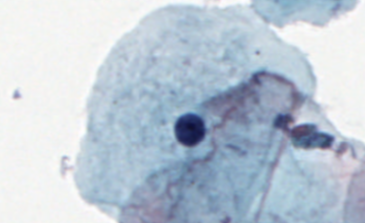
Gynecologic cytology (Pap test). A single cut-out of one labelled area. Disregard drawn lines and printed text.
This shows superficial squamous cell(s).